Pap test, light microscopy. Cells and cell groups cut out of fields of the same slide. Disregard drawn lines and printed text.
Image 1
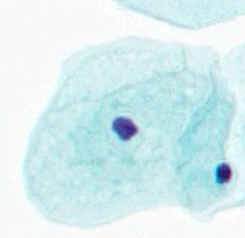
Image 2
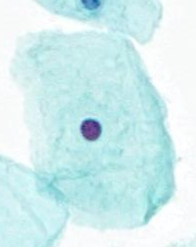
{"image_1": "superficial squamous cell(s)", "image_2": "superficial squamous cell(s)"}